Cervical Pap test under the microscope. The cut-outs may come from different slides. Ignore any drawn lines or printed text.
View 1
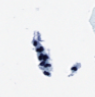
Interpretation: polymorphonuclear neutrophil(s).
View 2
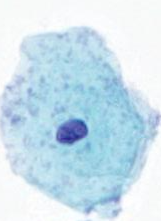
Intermediate squamous cell(s).
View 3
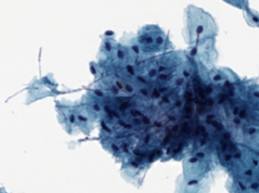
Interpretation: Candida spp.
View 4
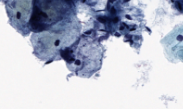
The finding here is Gardnerella vaginalis (shift in flora suggestive of bacterial vaginosis).
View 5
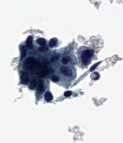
The finding here is high-grade squamous intraepithelial lesion (HSIL).